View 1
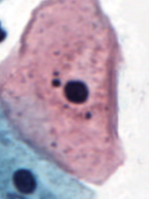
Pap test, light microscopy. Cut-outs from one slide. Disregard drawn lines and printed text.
Superficial squamous cell(s).
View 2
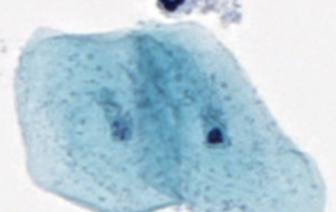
This shows superficial squamous cell(s).
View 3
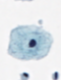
Interpretation: intermediate squamous cell(s).
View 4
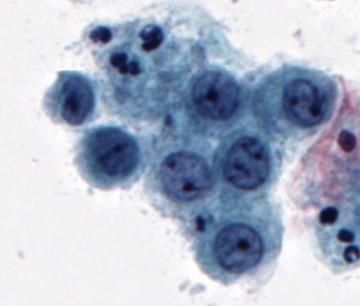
Interpretation: basal cell(s).
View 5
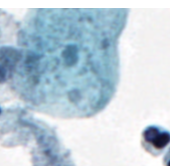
This shows superficial squamous cell(s).
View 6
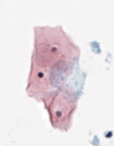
The finding here is superficial squamous cell(s).